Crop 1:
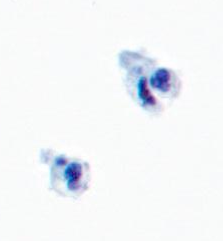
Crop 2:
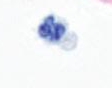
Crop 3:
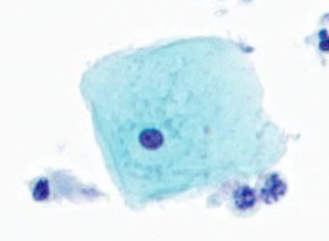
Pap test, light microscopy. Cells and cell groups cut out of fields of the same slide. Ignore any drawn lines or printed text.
Crop 1: neutrophil(s)
Crop 2: neutrophil(s)
Crop 3: intermediate squamous cell(s)